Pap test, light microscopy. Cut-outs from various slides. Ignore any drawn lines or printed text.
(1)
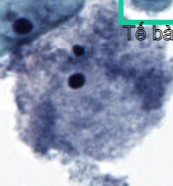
Finding: Gardnerella vaginalis
Category: organism
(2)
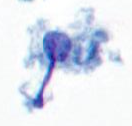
Finding: histiocyte(s)
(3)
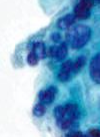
Finding: polymorphonuclear neutrophil(s)
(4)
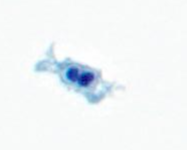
Finding: polymorphonuclear neutrophil(s)
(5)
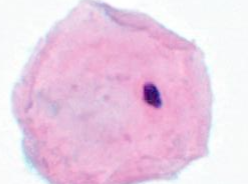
Finding: superficial squamous cell(s)
Category: normal cellular component